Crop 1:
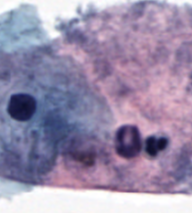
Papanicolaou-stained cervical cytology.
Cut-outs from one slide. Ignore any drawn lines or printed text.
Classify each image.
Read as superficial squamous cell(s).
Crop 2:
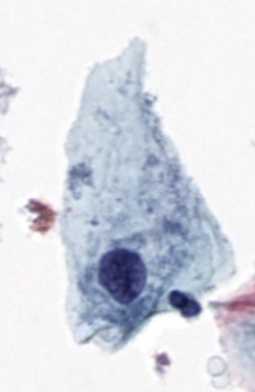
This shows atypical squamous cells of undetermined significance (ASC-US).
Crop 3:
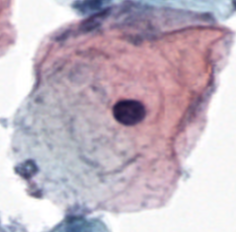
Superficial squamous cell(s). Category: normal cellular component.
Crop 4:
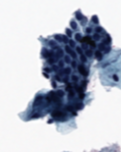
Read as endocervical glandular cell(s).
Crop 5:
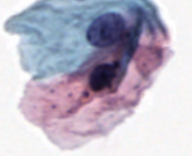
Seen here: atypical squamous cells of undetermined significance (ASC-US) (category: epithelial cell abnormality, squamous).